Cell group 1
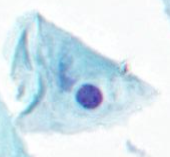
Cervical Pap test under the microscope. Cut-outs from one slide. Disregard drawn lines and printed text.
Finding: intermediate squamous cell(s)
Category: normal cellular component
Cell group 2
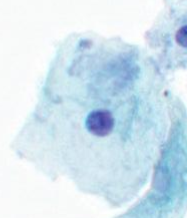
Finding: intermediate squamous cell(s)
Category: normal cellular component
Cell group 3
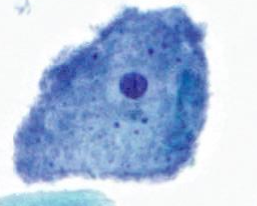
Finding: Gardnerella vaginalis (shift in flora suggestive of bacterial vaginosis)
Category: organism
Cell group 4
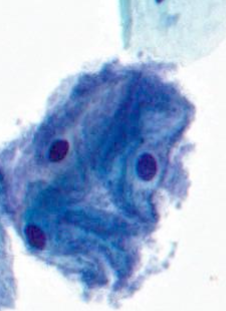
Finding: Gardnerella vaginalis (shift in flora suggestive of bacterial vaginosis)
Category: organism